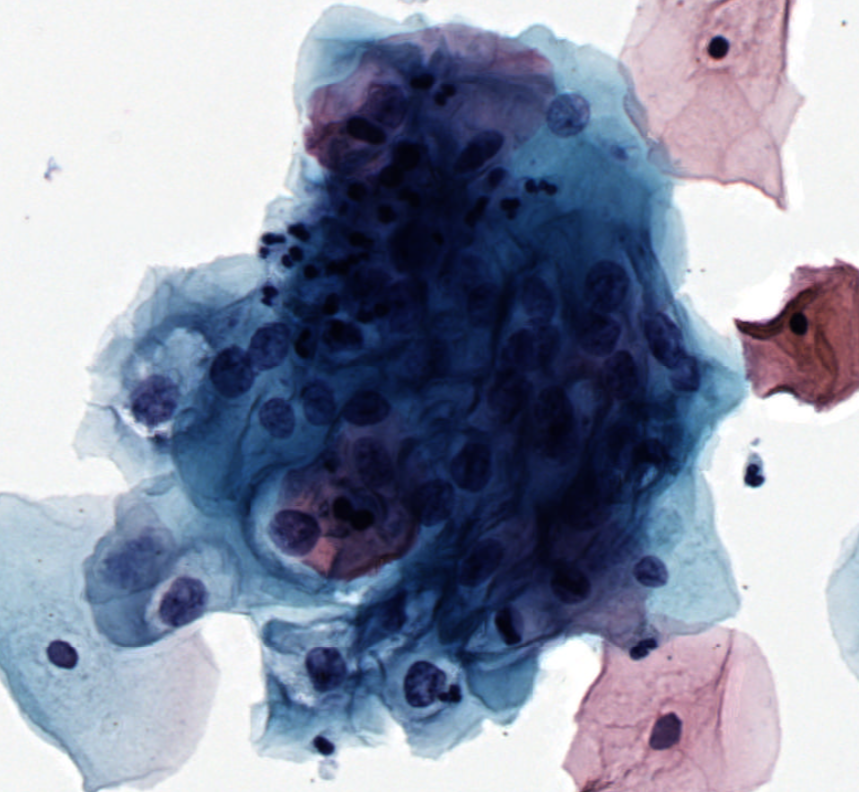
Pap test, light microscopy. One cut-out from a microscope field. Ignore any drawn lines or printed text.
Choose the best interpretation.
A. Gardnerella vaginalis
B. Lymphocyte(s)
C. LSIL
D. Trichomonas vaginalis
C. LSIL